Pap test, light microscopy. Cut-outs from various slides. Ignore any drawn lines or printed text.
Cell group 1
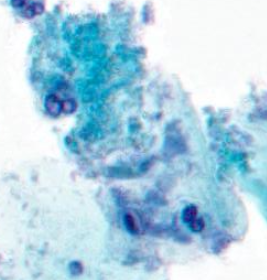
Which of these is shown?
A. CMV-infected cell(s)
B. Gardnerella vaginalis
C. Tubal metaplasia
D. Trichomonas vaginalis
B. Gardnerella vaginalis
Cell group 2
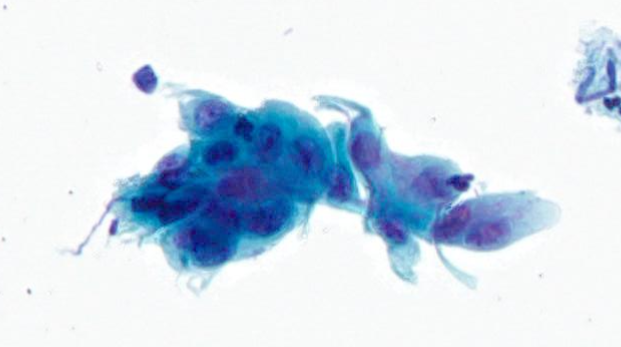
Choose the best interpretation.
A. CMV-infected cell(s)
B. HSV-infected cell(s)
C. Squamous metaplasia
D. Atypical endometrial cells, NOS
C. Squamous metaplasia